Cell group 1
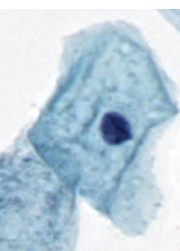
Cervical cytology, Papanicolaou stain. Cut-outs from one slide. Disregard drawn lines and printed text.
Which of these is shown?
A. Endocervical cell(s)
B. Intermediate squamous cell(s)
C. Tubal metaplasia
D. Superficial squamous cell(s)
B. Intermediate squamous cell(s)
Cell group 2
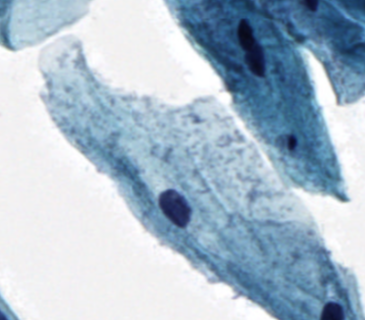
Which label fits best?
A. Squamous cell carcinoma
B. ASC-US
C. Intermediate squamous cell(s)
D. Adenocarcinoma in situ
C. Intermediate squamous cell(s)
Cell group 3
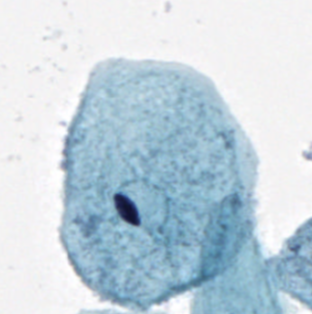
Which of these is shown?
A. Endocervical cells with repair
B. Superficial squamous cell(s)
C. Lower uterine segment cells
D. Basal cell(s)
B. Superficial squamous cell(s)